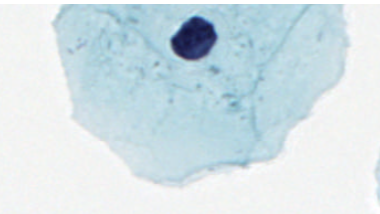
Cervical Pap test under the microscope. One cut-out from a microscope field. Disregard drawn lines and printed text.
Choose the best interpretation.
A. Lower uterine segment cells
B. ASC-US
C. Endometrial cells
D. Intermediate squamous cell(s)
D. Intermediate squamous cell(s)